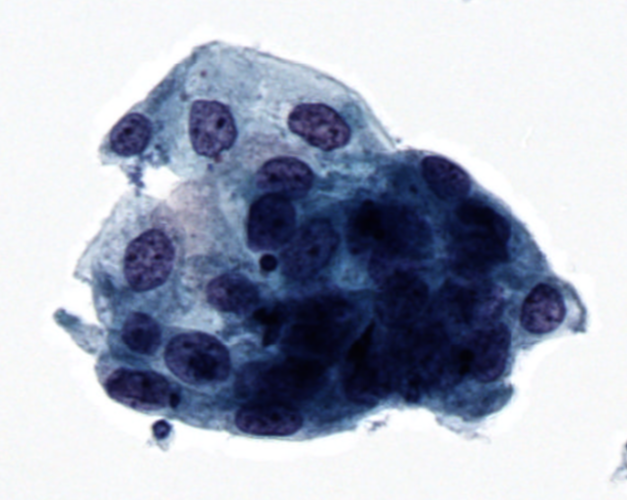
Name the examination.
Papanicolaou-stained cervical cytology.
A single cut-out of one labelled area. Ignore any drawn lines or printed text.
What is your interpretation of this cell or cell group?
High-grade squamous intraepithelial lesion (HSIL).